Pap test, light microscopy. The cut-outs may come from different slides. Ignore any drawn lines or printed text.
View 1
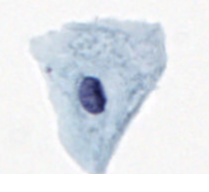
{"finding": "intermediate squamous cell(s)", "category": "normal cellular component"}
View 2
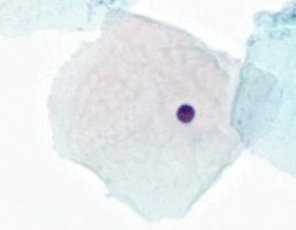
{"finding": "superficial squamous cell(s)", "category": "normal cellular component"}
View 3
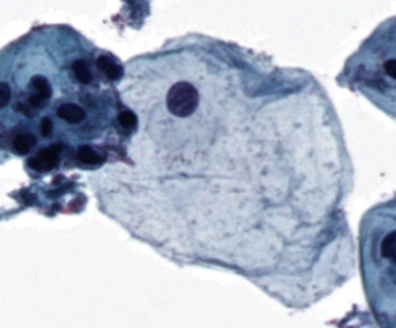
{"finding": "intermediate squamous cell(s)", "category": "normal cellular component"}
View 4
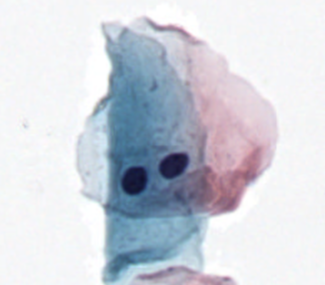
{"finding": "superficial squamous cell(s)", "category": "normal cellular component"}
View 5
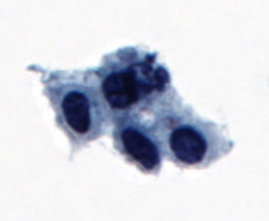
{"finding": "HSIL", "category": "epithelial cell abnormality, squamous"}